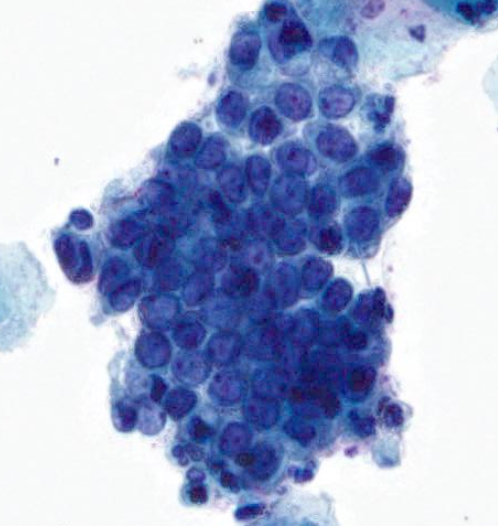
Cervical cytology, Papanicolaou stain.
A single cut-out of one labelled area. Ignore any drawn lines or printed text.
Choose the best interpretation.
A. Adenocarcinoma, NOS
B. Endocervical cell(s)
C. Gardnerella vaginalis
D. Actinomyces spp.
B. Endocervical cell(s)